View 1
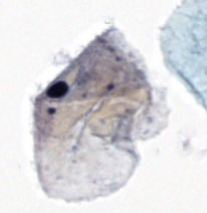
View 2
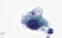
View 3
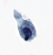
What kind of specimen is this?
Pap test, light microscopy.
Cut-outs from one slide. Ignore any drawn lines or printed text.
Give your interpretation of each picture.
View 1: superficial squamous cell(s)
View 2: low-grade squamous intraepithelial lesion (LSIL)
View 3: low-grade squamous intraepithelial lesion (LSIL)